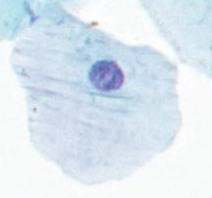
Cervical cytology, Papanicolaou stain.
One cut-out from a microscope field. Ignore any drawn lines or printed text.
Intermediate squamous cell(s). Category: normal cellular component.